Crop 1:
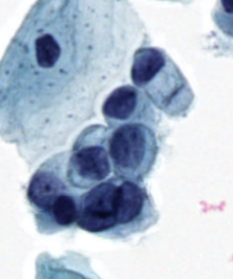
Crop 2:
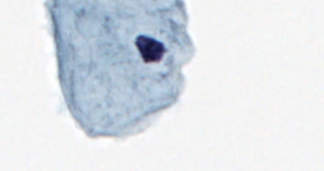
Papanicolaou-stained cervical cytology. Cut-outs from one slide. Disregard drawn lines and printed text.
Crop 1: endocervical glandular cell(s)
Crop 2: intermediate squamous cell(s)